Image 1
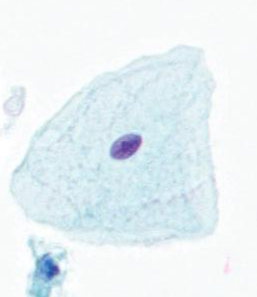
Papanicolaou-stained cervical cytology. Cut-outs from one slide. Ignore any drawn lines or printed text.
Seen here: intermediate squamous cell(s) (category: normal cellular component).
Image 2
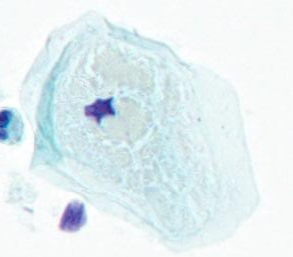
Seen here: superficial squamous cell(s) (category: normal cellular component).
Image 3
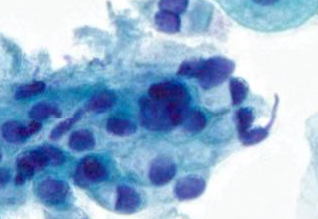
Interpretation: atypical glandular cells, favor neoplastic (AGC-FN).
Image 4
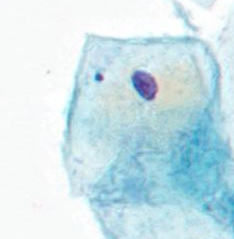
Intermediate squamous cell(s). Category: normal cellular component.
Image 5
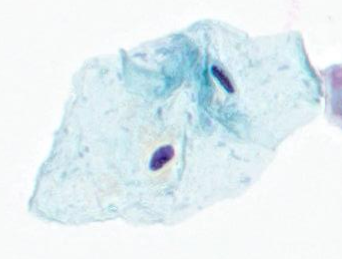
Seen here: superficial squamous cell(s) (category: normal cellular component).
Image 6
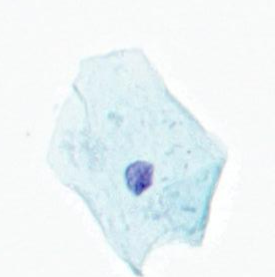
Seen here: intermediate squamous cell(s) (category: normal cellular component).
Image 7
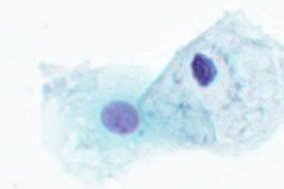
This shows intermediate squamous cell(s).
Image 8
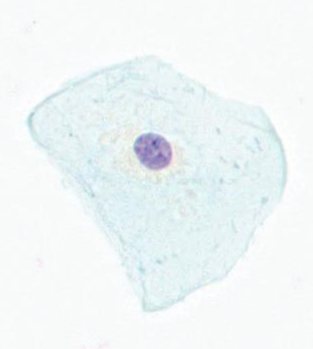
Seen here: intermediate squamous cell(s) (category: normal cellular component).